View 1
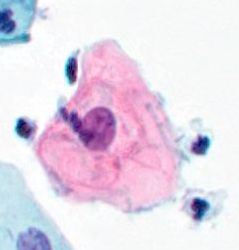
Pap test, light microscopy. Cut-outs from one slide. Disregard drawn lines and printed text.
Interpretation: ASC-US.
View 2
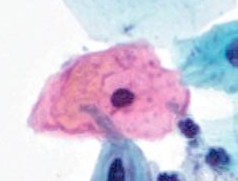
Read as superficial squamous cell(s).
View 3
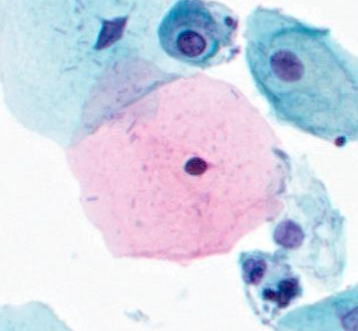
Read as superficial squamous cell(s).
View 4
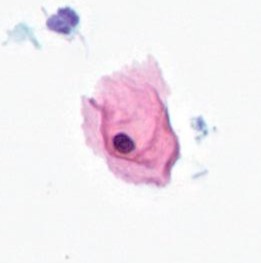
Superficial squamous cell(s). Category: normal cellular component.
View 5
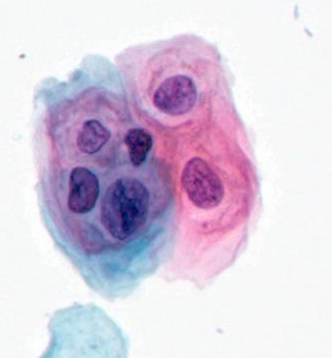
ASC-US.